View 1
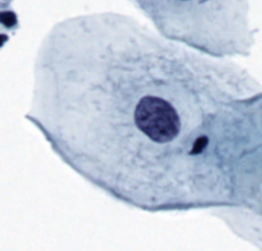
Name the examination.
Cervical Pap test under the microscope.
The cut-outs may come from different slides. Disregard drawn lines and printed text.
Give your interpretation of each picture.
Interpretation: intermediate squamous cell(s).
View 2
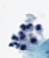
This shows neutrophil(s).
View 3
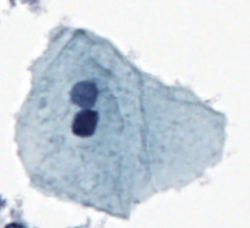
Intermediate squamous cell(s).
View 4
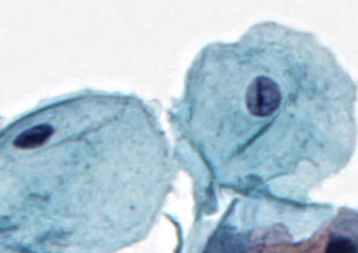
Seen here: intermediate squamous cell(s) (category: normal cellular component).
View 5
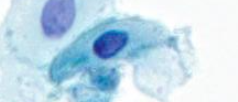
The finding here is squamous metaplasia.